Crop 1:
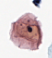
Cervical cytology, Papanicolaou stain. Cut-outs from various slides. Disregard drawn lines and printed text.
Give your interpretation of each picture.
This shows superficial squamous cell(s).
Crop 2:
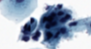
Read as endocervical cell(s).
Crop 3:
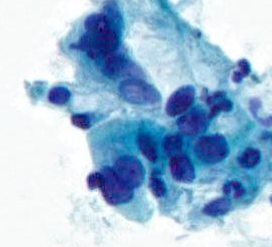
This shows atypical glandular cells, favor neoplastic (AGC-FN).
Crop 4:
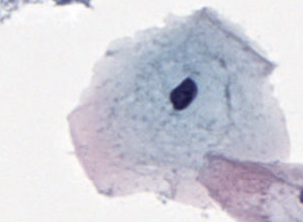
Seen here: intermediate squamous cell(s) (category: normal cellular component).